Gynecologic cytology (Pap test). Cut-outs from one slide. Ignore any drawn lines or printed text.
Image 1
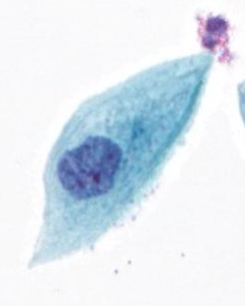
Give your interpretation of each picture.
The finding here is atypical squamous cells, cannot exclude HSIL (ASC-H).
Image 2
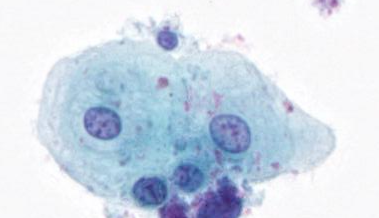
Seen here: squamous metaplasia (category: non-neoplastic finding).